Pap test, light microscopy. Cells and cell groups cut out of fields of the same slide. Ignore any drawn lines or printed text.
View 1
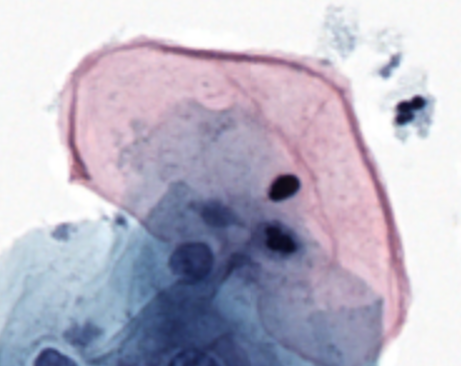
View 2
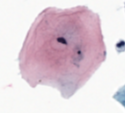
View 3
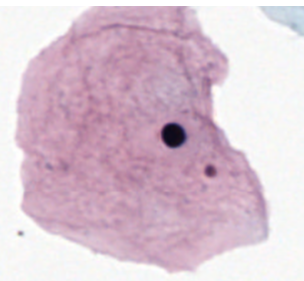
View 1: superficial squamous cell(s)
View 2: superficial squamous cell(s)
View 3: superficial squamous cell(s)